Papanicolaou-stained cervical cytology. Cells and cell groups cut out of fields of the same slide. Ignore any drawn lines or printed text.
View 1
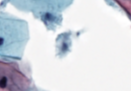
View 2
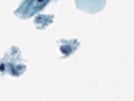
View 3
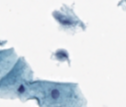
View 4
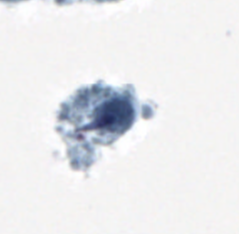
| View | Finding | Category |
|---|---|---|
| 1 | Trichomonas vaginalis | organism |
| 2 | Trichomonas vaginalis | organism |
| 3 | Trichomonas vaginalis | organism |
| 4 | Trichomonas vaginalis | organism |